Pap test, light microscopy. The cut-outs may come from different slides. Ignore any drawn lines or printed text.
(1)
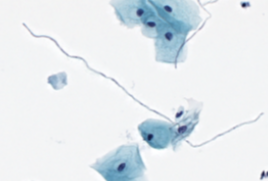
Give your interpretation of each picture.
Fungal organisms morphologically consistent with Candida spp.
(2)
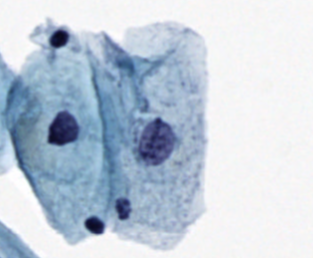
This shows intermediate squamous cell(s).
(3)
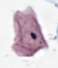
Superficial squamous cell(s).
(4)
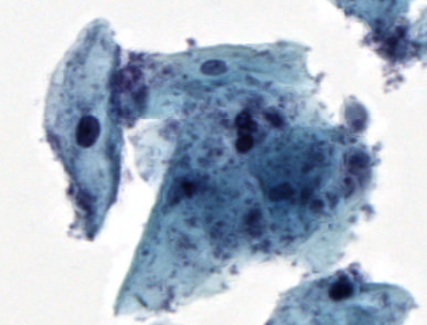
Interpretation: Gardnerella vaginalis.
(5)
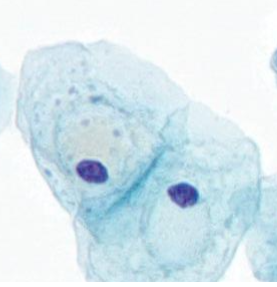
Interpretation: intermediate squamous cell(s).
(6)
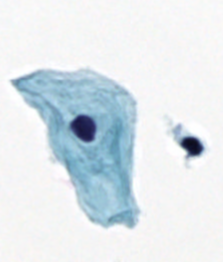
Intermediate squamous cell(s). Category: normal cellular component.